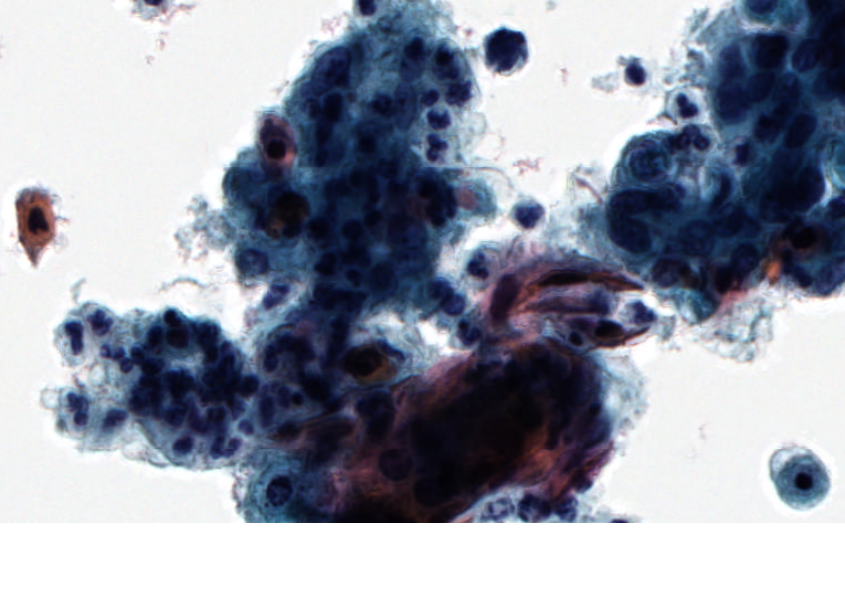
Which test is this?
Papanicolaou-stained cervical cytology.
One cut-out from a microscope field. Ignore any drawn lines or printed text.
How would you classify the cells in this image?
Read as squamous cell carcinoma.